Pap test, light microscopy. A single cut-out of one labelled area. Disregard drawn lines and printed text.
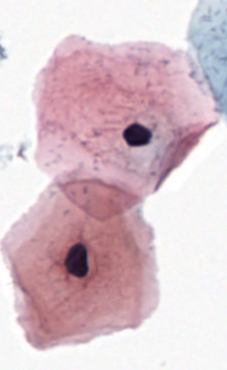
Finding: superficial squamous cell(s)
Category: normal cellular component